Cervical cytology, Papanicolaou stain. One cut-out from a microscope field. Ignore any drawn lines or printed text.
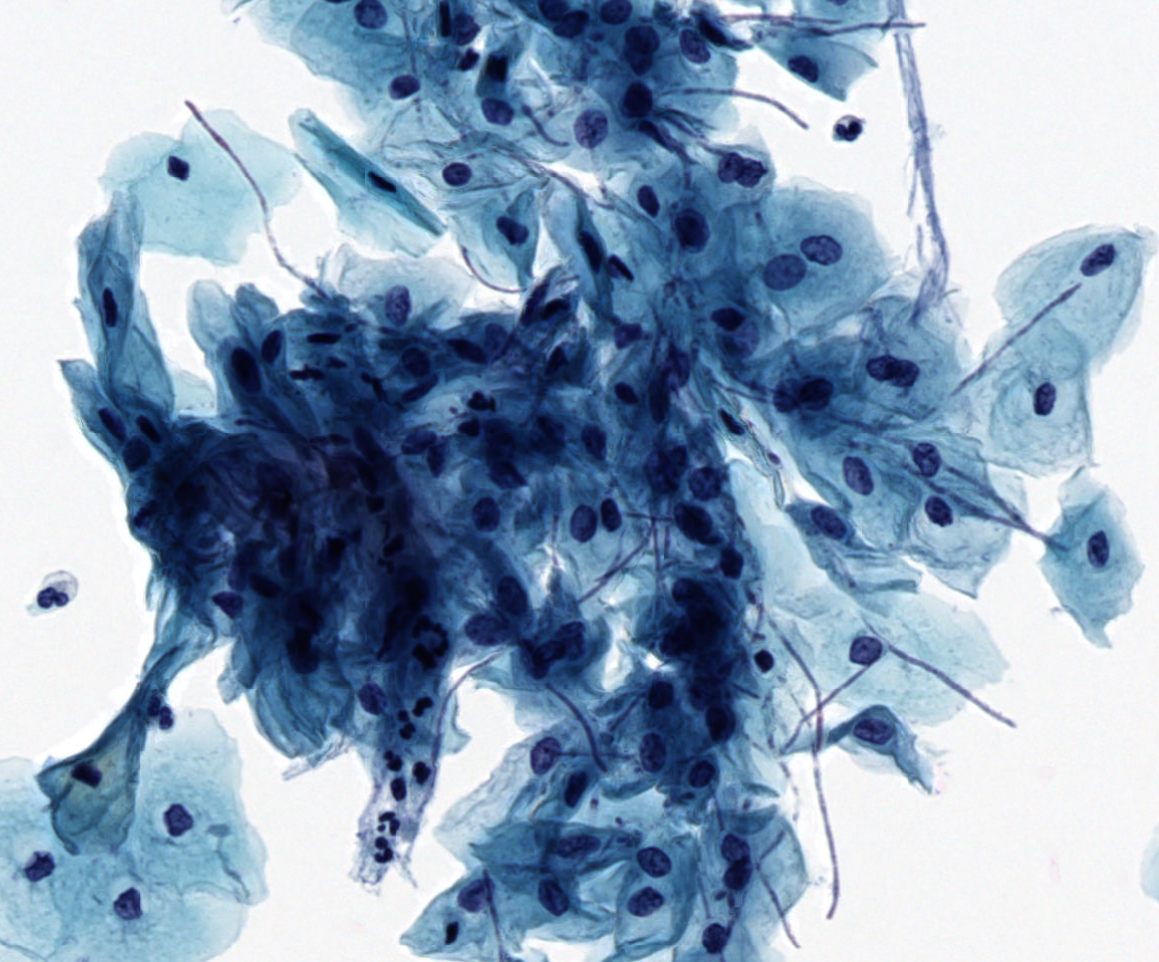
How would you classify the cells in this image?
The finding here is Candida spp.